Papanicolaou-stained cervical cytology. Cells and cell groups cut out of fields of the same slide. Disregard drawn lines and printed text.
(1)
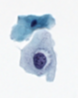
{"finding": "LSIL", "category": "epithelial cell abnormality, squamous"}
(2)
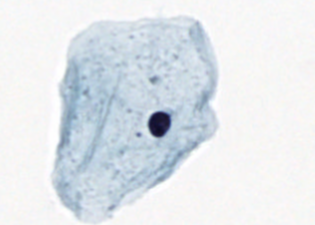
{"finding": "superficial squamous cell(s)", "category": "normal cellular component"}
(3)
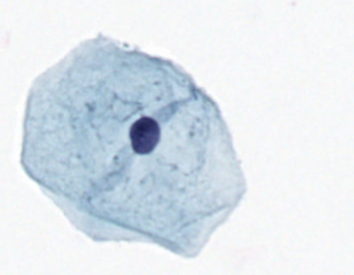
{"finding": "intermediate squamous cell(s)", "category": "normal cellular component"}